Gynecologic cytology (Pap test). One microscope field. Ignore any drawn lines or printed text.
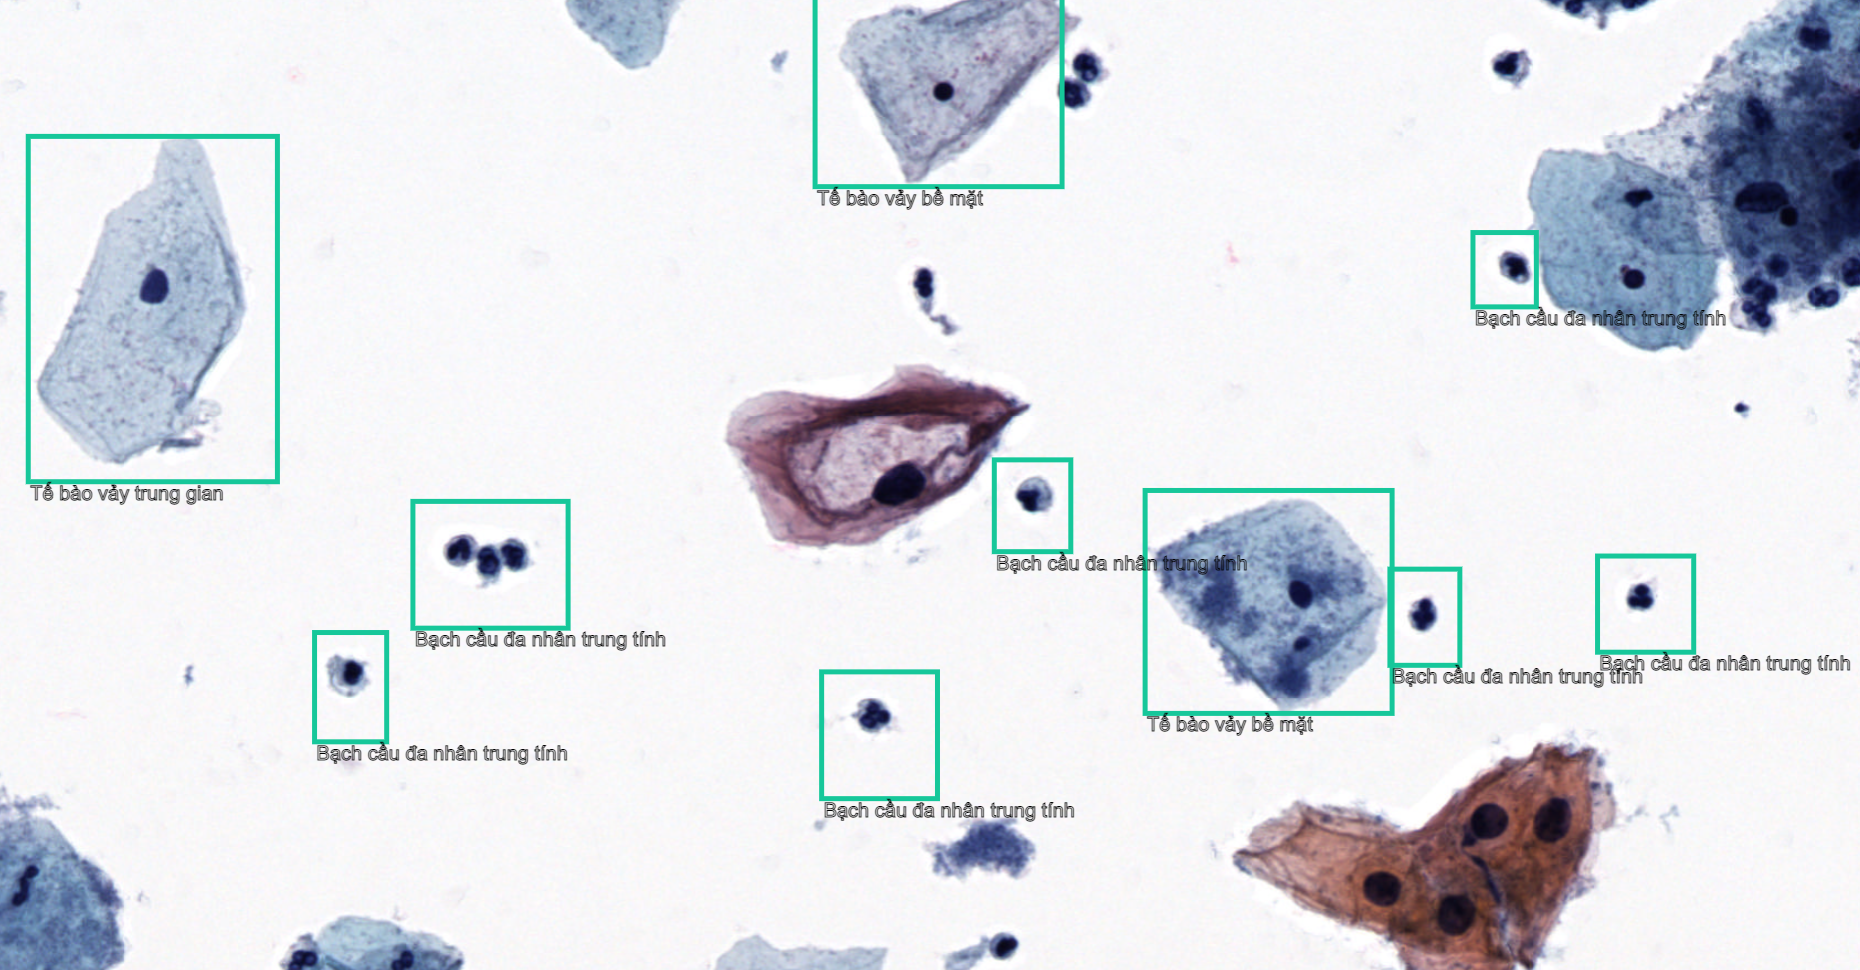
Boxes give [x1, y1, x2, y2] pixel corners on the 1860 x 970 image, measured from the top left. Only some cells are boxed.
- [28, 136, 277, 482]: intermediate squamous cell(s)
- [315, 633, 387, 742]: polymorphonuclear neutrophil(s)
- [413, 501, 568, 628]: polymorphonuclear neutrophil(s)
- [682, 307, 1010, 571]: low-grade squamous intraepithelial lesion (LSIL)
- [815, 0, 1062, 187]: superficial squamous cell(s)
- [822, 672, 937, 799]: polymorphonuclear neutrophil(s)
- [994, 460, 1071, 552]: polymorphonuclear neutrophil(s)
- [1145, 490, 1392, 713]: Gardnerella vaginalis (shift in flora suggestive of bacterial vaginosis)
- [1390, 569, 1460, 665]: polymorphonuclear neutrophil(s)
- [1473, 233, 1536, 307]: polymorphonuclear neutrophil(s)
- [1598, 556, 1694, 652]: polymorphonuclear neutrophil(s)